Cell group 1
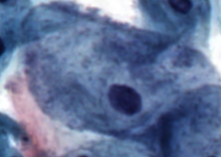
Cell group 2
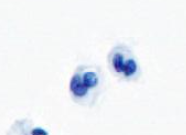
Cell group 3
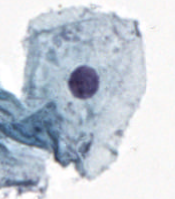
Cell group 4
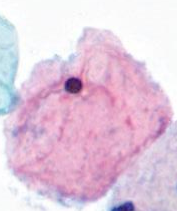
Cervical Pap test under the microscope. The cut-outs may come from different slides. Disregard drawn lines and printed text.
{"cell_group_1": "Gardnerella vaginalis", "cell_group_2": "neutrophil(s)", "cell_group_3": "intermediate squamous cell(s)", "cell_group_4": "superficial squamous cell(s)"}